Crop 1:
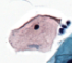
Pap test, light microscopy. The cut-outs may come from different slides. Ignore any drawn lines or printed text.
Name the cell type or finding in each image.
Superficial squamous cell(s). Category: normal cellular component.
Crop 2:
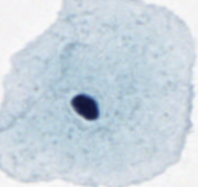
Superficial squamous cell(s). Category: normal cellular component.
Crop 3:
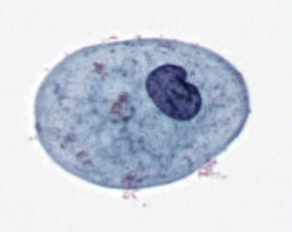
Seen here: intermediate squamous cell(s) (category: normal cellular component).
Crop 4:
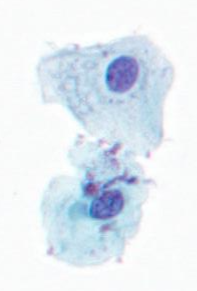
This shows intermediate squamous cell(s).